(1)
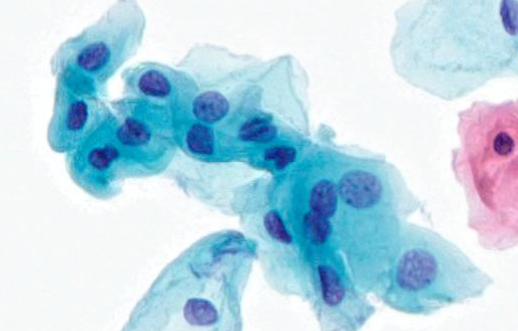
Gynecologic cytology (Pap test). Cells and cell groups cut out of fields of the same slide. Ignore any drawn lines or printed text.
Seen here: squamous metaplasia (category: non-neoplastic finding).
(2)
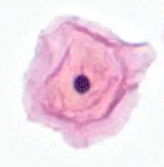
This shows superficial squamous cell(s).
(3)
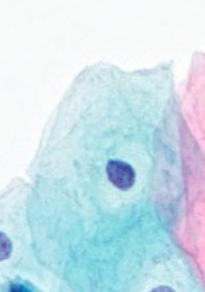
Intermediate squamous cell(s). Category: normal cellular component.
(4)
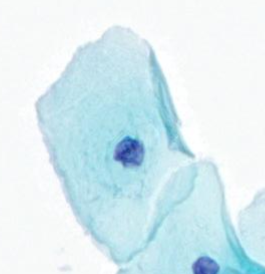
Intermediate squamous cell(s). Category: normal cellular component.
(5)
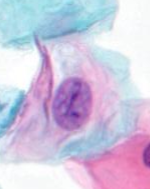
Read as atypical squamous cells of undetermined significance (ASC-US).
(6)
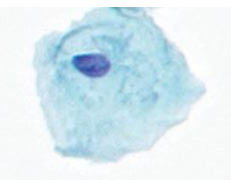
Seen here: intermediate squamous cell(s) (category: normal cellular component).